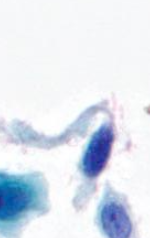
Cervical Pap test under the microscope.
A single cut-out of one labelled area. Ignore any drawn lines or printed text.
Finding: endocervical cell(s)
Category: normal cellular component